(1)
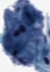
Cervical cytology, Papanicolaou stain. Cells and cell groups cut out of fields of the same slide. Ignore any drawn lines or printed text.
The finding here is shift in flora suggestive of bacterial vaginosis.
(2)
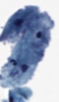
Interpretation: shift in flora suggestive of bacterial vaginosis.
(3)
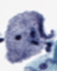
This shows shift in flora suggestive of bacterial vaginosis.
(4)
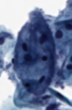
Seen here: shift in flora suggestive of bacterial vaginosis (category: organism).